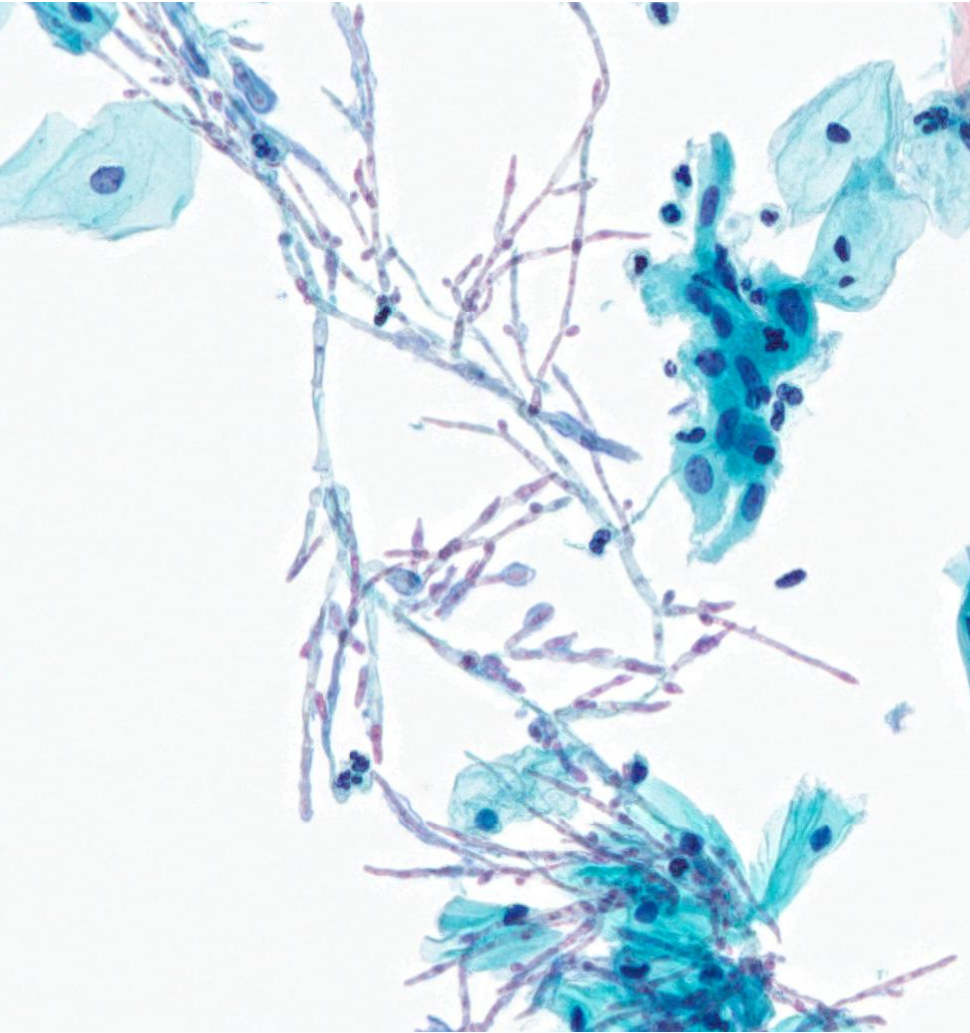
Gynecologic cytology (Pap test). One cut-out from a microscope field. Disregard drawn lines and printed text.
Finding: fungal organisms morphologically consistent with Candida spp.
Category: organism